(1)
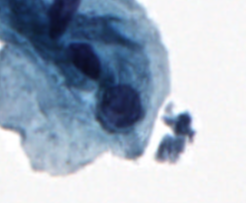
Pap test, light microscopy.
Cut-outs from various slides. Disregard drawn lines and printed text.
This shows ASC-US.
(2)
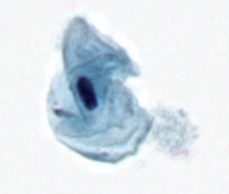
Seen here: intermediate squamous cell(s) (category: normal cellular component).
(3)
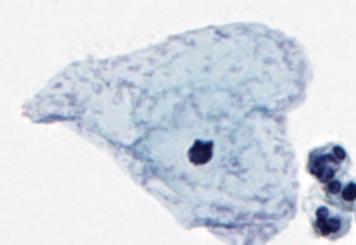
Seen here: superficial squamous cell(s) (category: normal cellular component).
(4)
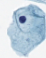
Interpretation: squamous cell(s) with repair.
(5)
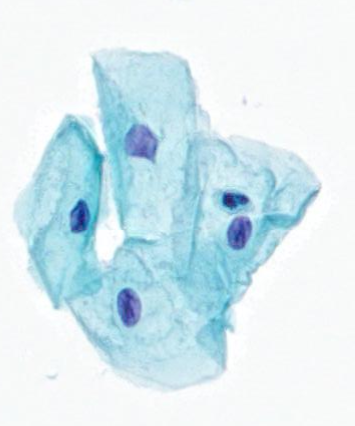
Interpretation: intermediate squamous cell(s).